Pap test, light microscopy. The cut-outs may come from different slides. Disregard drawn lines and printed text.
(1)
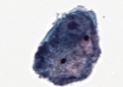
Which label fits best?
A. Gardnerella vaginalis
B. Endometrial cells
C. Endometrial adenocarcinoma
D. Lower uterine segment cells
A. Gardnerella vaginalis
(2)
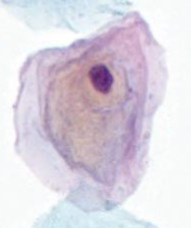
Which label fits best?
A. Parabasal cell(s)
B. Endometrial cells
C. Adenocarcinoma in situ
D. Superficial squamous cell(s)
D. Superficial squamous cell(s)